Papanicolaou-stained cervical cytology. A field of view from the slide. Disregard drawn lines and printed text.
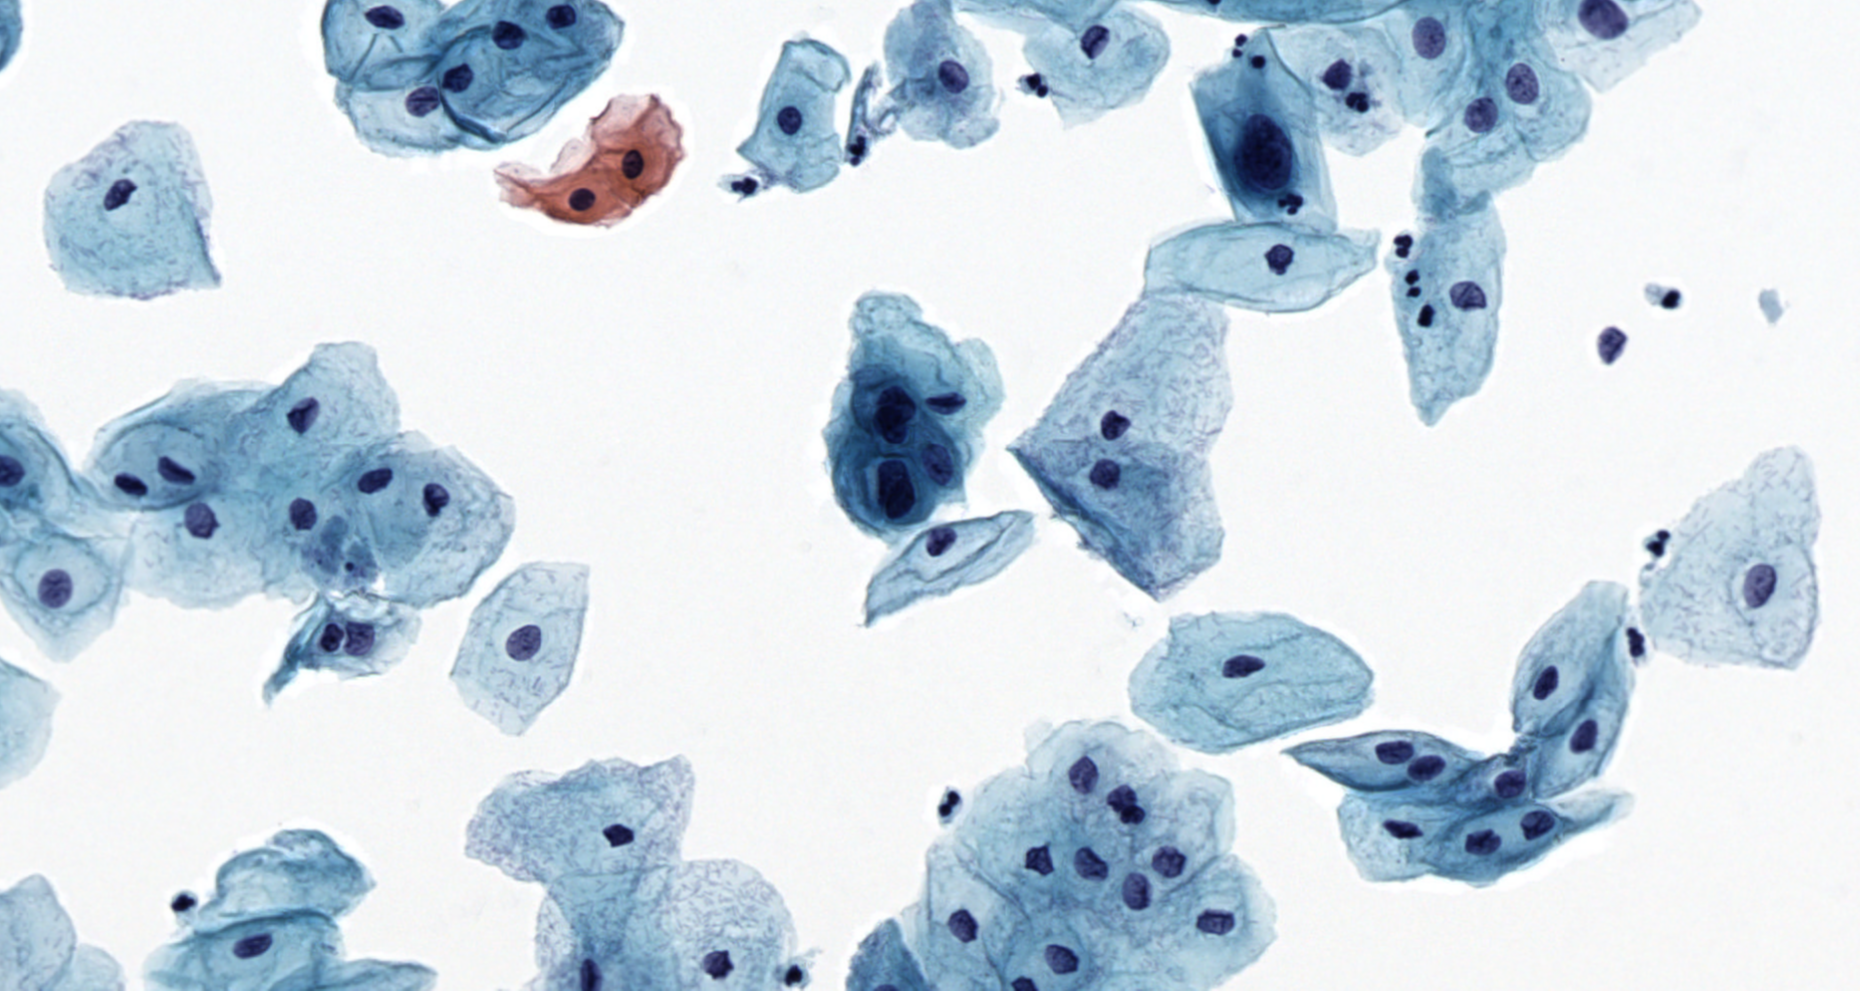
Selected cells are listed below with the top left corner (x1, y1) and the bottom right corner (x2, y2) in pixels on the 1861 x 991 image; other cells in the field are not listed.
- x1=22, y1=127, x2=280, y2=330: intermediate squamous cell(s)
- x1=426, y1=558, x2=625, y2=746: intermediate squamous cell(s)
- x1=477, y1=55, x2=708, y2=269: superficial squamous cell(s)
- x1=789, y1=309, x2=995, y2=551: low-grade squamous intraepithelial lesion (LSIL)
- x1=872, y1=656, x2=1312, y2=991: intermediate squamous cell(s)
- x1=1010, y1=269, x2=1279, y2=582: intermediate squamous cell(s)
- x1=1343, y1=0, x2=1677, y2=403: intermediate squamous cell(s)
- x1=1618, y1=437, x2=1821, y2=715: intermediate squamous cell(s)